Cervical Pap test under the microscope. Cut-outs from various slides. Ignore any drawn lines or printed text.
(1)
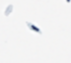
The finding here is endocervical glandular cell(s).
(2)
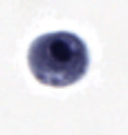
This shows basal cell(s).
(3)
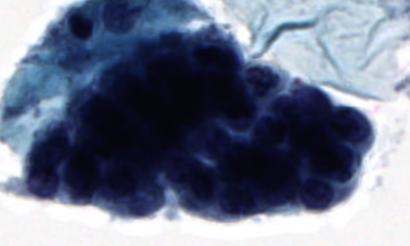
The finding here is endocervical glandular cell(s).
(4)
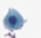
The finding here is squamous metaplasia.
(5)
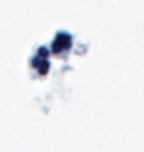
Read as polymorphonuclear neutrophil(s).
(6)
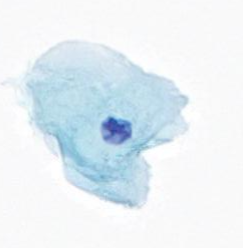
This shows intermediate squamous cell(s).
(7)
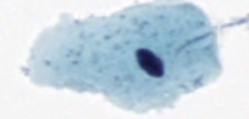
Read as superficial squamous cell(s).
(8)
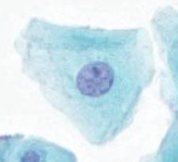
Interpretation: intermediate squamous cell(s).